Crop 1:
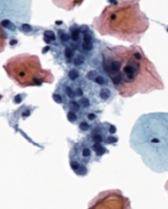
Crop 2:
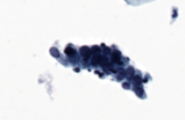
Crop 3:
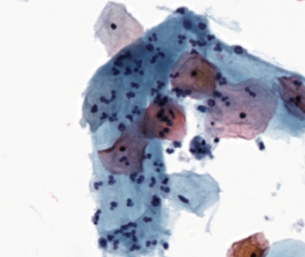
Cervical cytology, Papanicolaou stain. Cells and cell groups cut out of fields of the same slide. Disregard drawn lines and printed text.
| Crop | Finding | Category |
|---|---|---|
| 1 | endocervical cell(s) | normal cellular component |
| 2 | endocervical cell(s) | normal cellular component |
| 3 | neutrophil(s) | - |